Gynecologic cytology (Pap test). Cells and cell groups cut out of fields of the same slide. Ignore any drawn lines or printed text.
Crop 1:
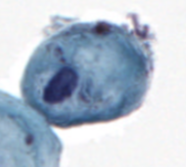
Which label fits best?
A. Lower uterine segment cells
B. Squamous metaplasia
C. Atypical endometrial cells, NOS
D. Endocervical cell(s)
B. Squamous metaplasia
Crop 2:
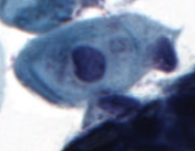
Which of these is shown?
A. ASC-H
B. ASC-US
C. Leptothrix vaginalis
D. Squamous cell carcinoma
B. ASC-US
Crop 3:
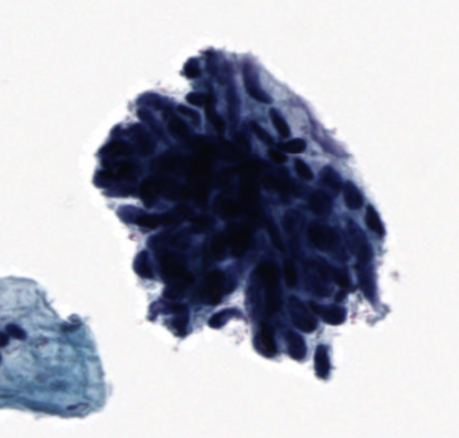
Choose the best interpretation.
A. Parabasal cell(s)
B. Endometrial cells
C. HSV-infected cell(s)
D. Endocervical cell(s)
D. Endocervical cell(s)